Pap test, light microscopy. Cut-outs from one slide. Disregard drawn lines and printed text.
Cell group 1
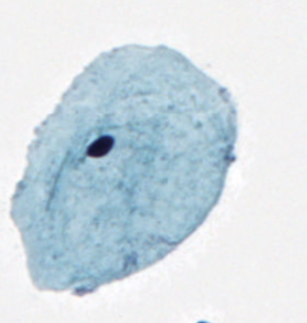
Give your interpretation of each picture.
This shows superficial squamous cell(s).
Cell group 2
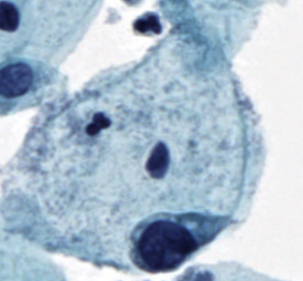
Seen here: superficial squamous cell(s) (category: normal cellular component).
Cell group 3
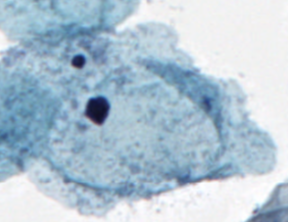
Interpretation: superficial squamous cell(s).
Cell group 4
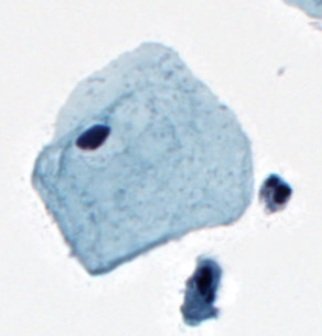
Seen here: superficial squamous cell(s) (category: normal cellular component).
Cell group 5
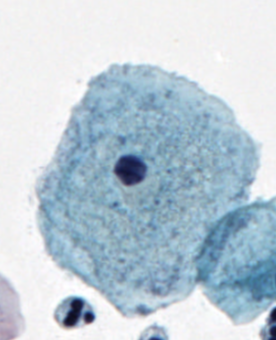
Seen here: intermediate squamous cell(s) (category: normal cellular component).